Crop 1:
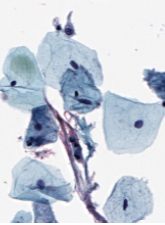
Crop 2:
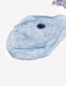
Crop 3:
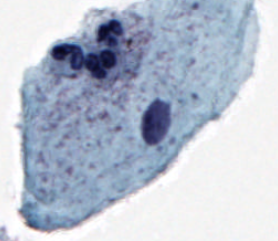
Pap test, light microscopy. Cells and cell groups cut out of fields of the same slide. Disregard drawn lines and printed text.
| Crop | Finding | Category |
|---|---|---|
| 1 | intermediate squamous cell(s) | normal cellular component |
| 2 | intermediate squamous cell(s) | normal cellular component |
| 3 | intermediate squamous cell(s) | normal cellular component |